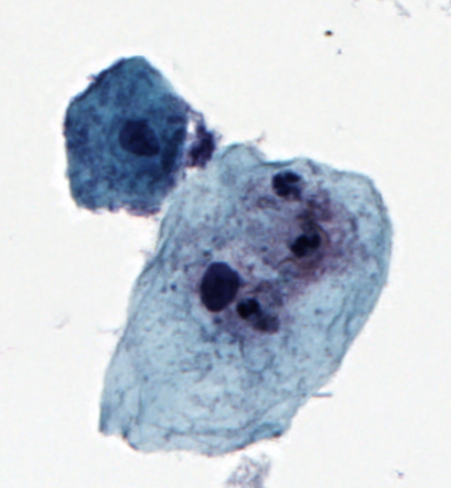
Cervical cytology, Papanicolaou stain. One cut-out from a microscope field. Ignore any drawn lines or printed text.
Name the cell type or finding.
Seen here: intermediate squamous cell(s) (category: normal cellular component).